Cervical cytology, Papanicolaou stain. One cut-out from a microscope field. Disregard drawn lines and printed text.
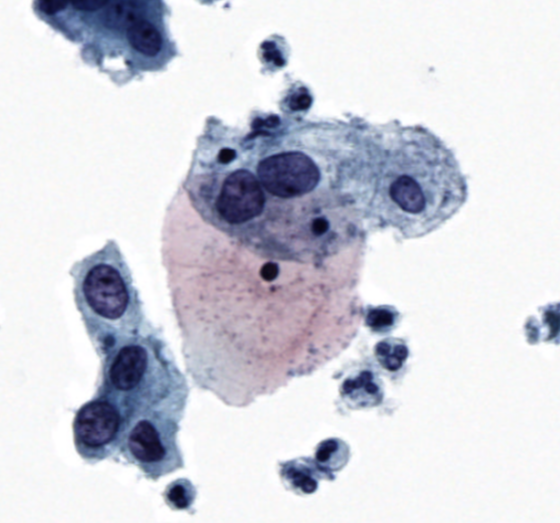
Finding: atypical squamous cells, cannot exclude HSIL (ASC-H)
Category: epithelial cell abnormality, squamous